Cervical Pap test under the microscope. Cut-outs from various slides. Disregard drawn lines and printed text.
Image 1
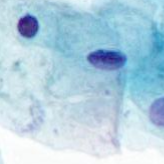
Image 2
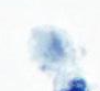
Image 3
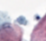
Image 1: intermediate squamous cell(s)
Image 2: Trichomonas vaginalis
Image 3: Trichomonas vaginalis